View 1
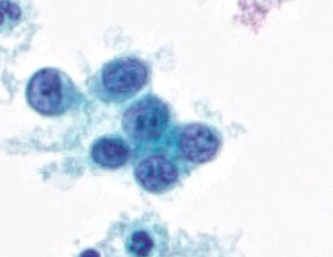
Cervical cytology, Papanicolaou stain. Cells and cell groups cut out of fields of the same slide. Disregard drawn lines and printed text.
Finding: endocervical adenocarcinoma
Category: epithelial cell abnormality, glandular
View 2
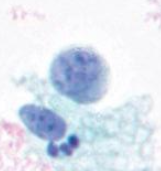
Finding: adenocarcinoma, NOS
Category: epithelial cell abnormality, glandular
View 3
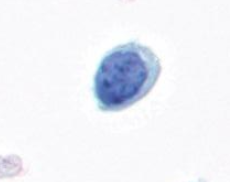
Finding: atypical glandular cells, favor neoplastic
Category: epithelial cell abnormality, glandular
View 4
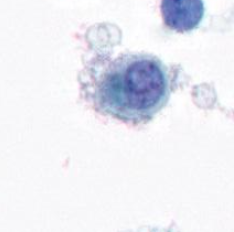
Finding: atypical glandular cells, favor neoplastic
Category: epithelial cell abnormality, glandular
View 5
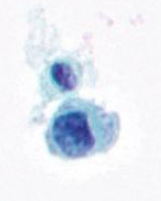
Finding: high-grade squamous intraepithelial lesion (HSIL)
Category: epithelial cell abnormality, squamous
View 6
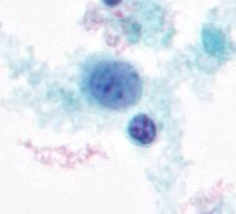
Finding: atypical glandular cells, favor neoplastic
Category: epithelial cell abnormality, glandular